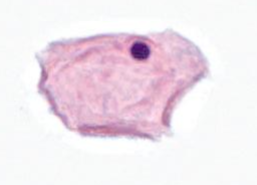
Cervical Pap test under the microscope.
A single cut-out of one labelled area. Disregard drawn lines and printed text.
Superficial squamous cell(s).